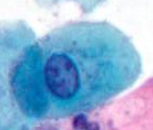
Cervical cytology, Papanicolaou stain.
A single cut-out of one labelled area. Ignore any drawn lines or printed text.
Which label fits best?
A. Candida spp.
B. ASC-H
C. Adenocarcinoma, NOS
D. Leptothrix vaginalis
B. ASC-H